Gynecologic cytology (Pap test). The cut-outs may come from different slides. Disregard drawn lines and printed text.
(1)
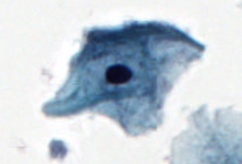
This shows intermediate squamous cell(s).
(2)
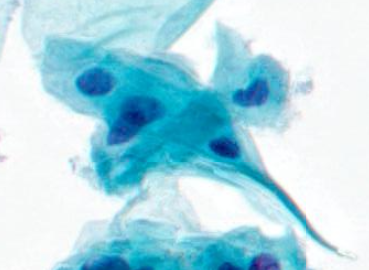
Squamous metaplasia.
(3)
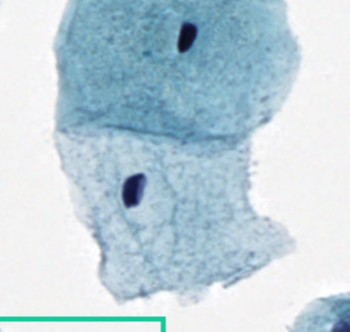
The finding here is superficial squamous cell(s).
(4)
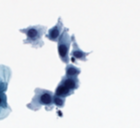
The finding here is squamous metaplasia.
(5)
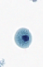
Interpretation: parabasal cell(s).